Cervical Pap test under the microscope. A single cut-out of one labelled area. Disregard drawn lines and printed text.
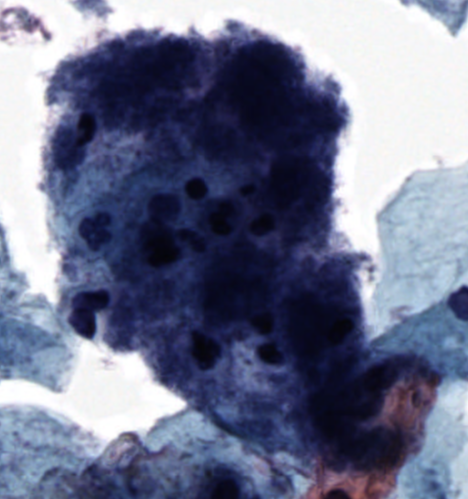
Gardnerella vaginalis (shift in flora suggestive of bacterial vaginosis).